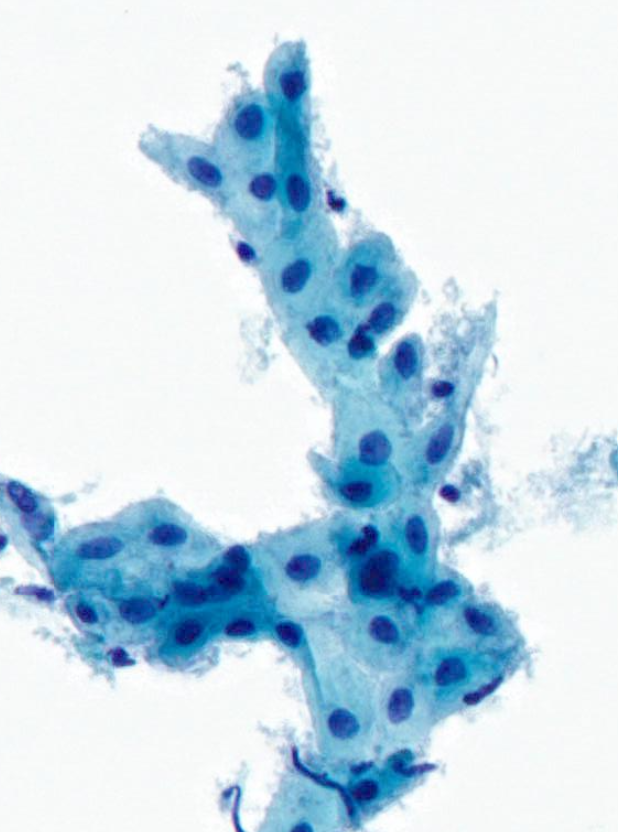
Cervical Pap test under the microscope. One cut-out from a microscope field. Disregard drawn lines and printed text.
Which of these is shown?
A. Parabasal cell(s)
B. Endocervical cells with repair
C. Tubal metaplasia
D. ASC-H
A. Parabasal cell(s)